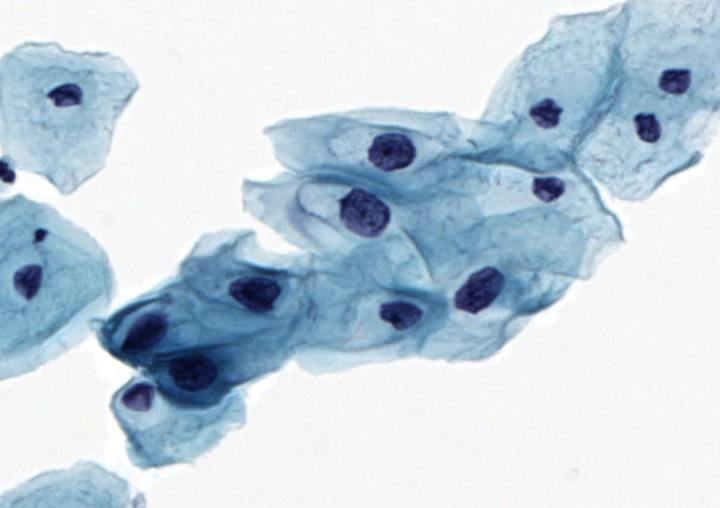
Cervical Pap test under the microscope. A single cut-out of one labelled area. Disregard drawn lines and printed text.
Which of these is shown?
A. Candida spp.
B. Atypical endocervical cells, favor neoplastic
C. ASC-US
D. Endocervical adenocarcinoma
C. ASC-US